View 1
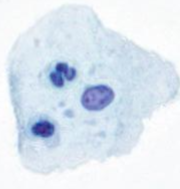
Cervical cytology, Papanicolaou stain.
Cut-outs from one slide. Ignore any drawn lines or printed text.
The finding here is intermediate squamous cell(s).
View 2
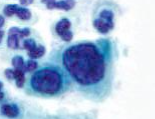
This shows HSIL.
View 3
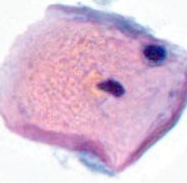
Superficial squamous cell(s). Category: normal cellular component.
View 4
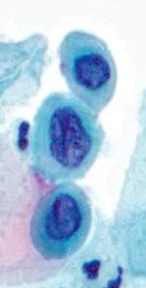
HSIL. Category: epithelial cell abnormality, squamous.